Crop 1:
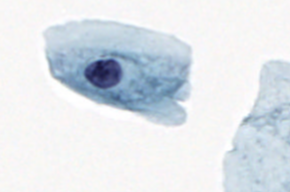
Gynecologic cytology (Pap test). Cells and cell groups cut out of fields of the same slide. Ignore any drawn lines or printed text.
{"finding": "intermediate squamous cell(s)", "category": "normal cellular component"}
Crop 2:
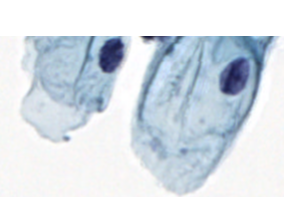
{"finding": "intermediate squamous cell(s)", "category": "normal cellular component"}
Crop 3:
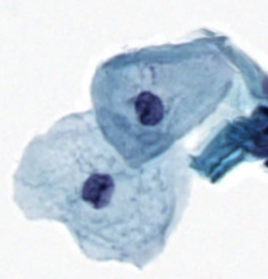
{"finding": "intermediate squamous cell(s)", "category": "normal cellular component"}
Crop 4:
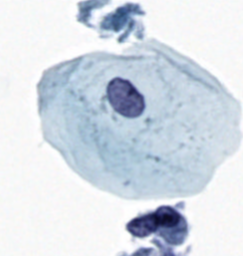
{"finding": "intermediate squamous cell(s)", "category": "normal cellular component"}